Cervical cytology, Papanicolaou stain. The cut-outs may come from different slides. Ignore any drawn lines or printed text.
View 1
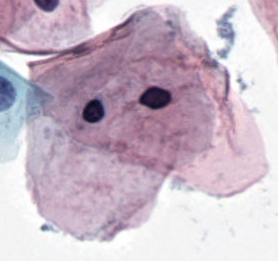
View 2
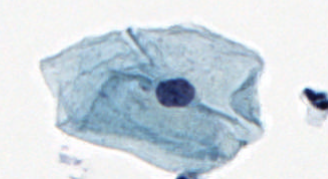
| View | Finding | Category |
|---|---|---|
| 1 | superficial squamous cell(s) | normal cellular component |
| 2 | intermediate squamous cell(s) | normal cellular component |